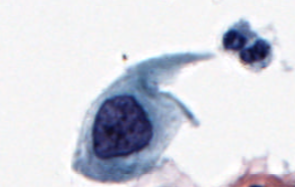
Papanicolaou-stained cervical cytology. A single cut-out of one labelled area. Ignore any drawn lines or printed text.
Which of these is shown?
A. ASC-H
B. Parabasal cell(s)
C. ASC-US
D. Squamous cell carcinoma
A. ASC-H